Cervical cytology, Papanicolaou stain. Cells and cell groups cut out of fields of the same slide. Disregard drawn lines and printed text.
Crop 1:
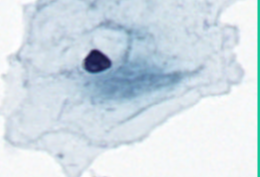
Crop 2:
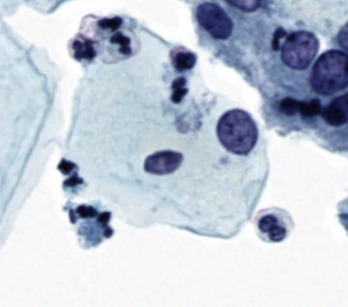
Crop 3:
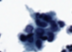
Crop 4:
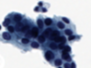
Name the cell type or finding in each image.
Crop 1: superficial squamous cell(s)
Crop 2: intermediate squamous cell(s)
Crop 3: HSIL
Crop 4: ASC-H